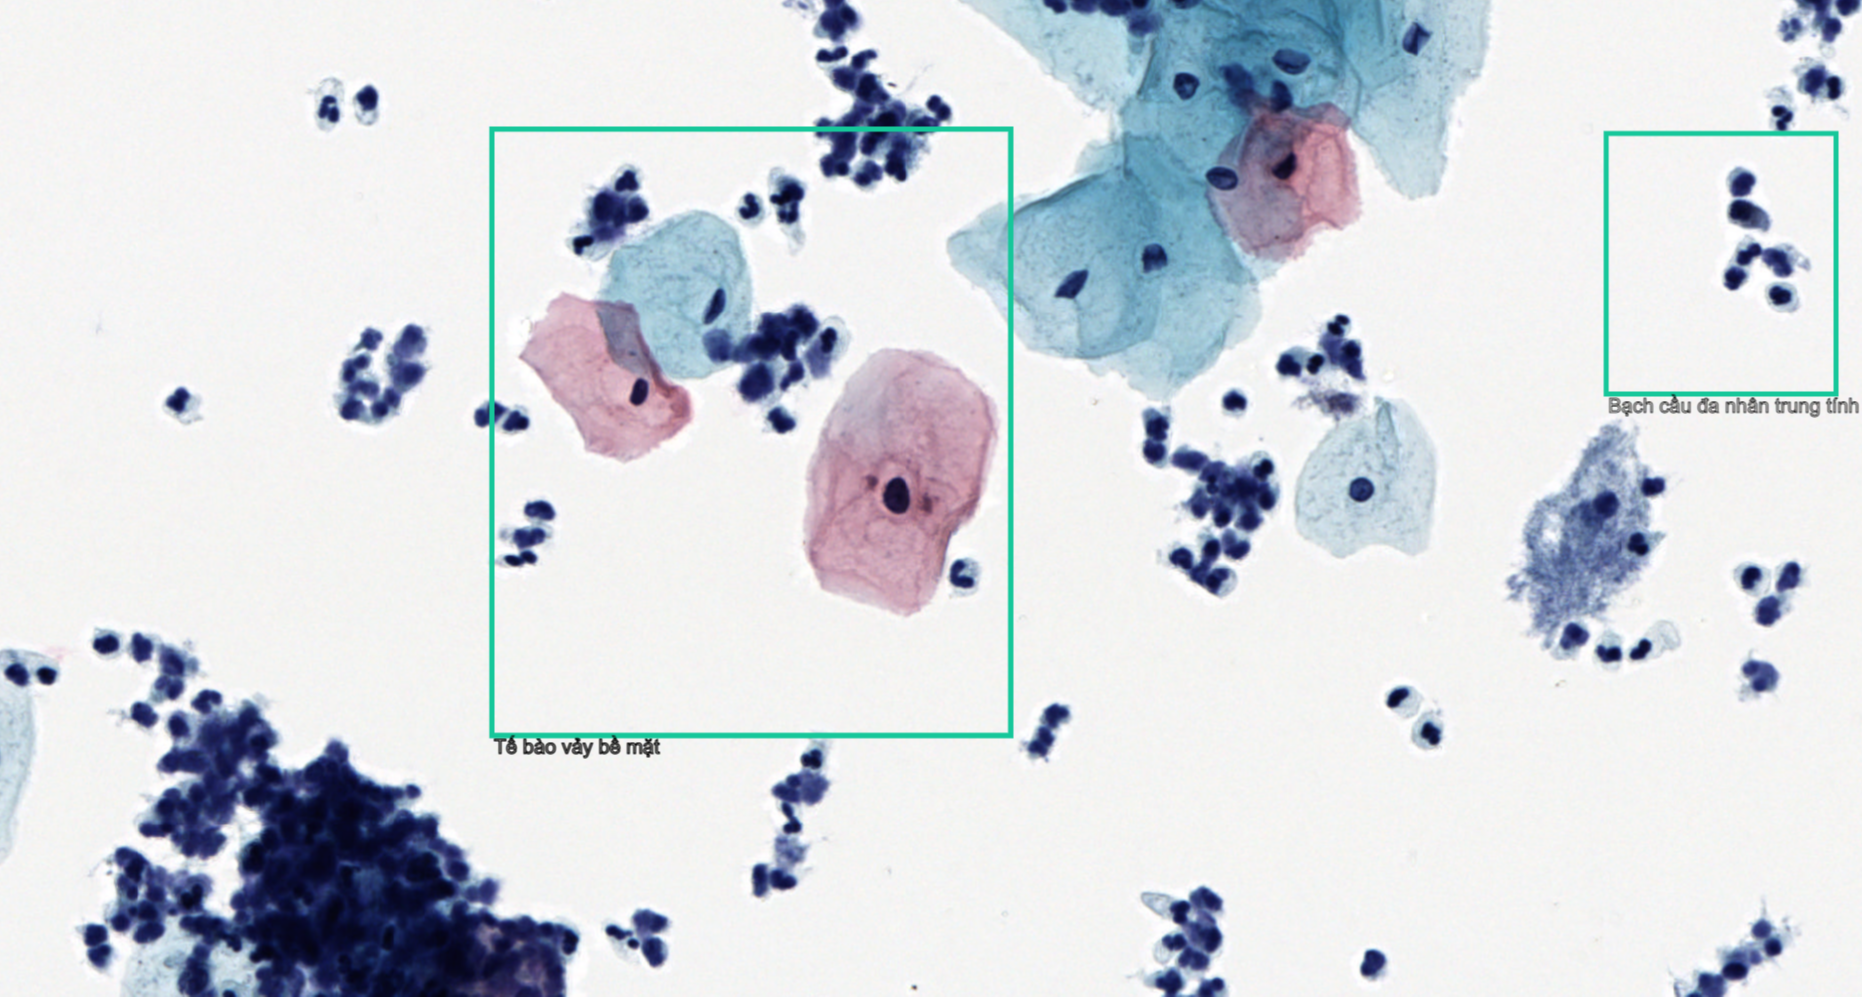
Gynecologic cytology (Pap test).
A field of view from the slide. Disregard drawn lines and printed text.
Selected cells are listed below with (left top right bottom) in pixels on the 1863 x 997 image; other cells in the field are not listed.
- (492 130 1011 736): superficial squamous cell(s)
- (1607 134 1837 395): neutrophil(s)